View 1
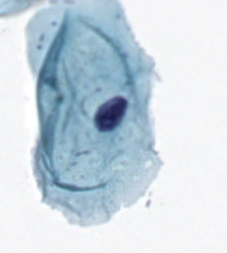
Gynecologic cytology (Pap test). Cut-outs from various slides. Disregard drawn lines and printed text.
Intermediate squamous cell(s).
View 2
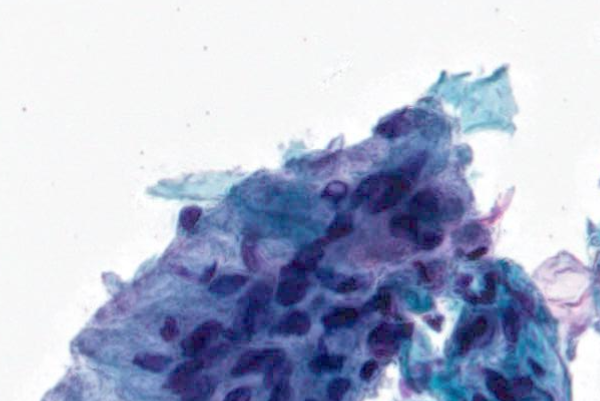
Read as endocervical cell(s).
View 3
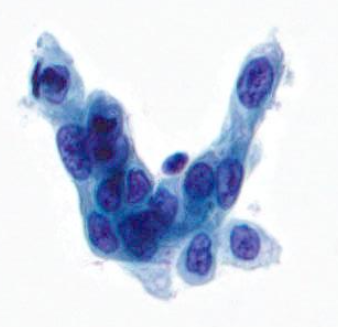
Read as atypical squamous cells, cannot exclude HSIL (ASC-H).
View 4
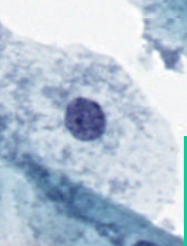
Seen here: intermediate squamous cell(s) (category: normal cellular component).
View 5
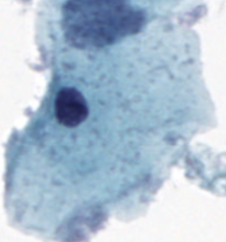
Intermediate squamous cell(s). Category: normal cellular component.
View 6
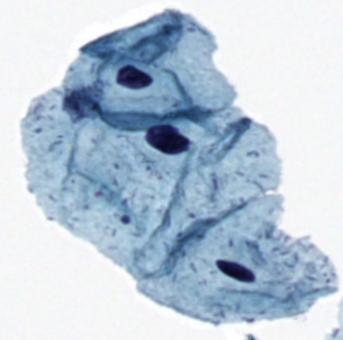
Read as intermediate squamous cell(s).
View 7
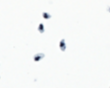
Neutrophil(s).
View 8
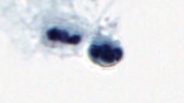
Interpretation: neutrophil(s).